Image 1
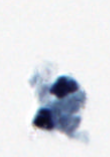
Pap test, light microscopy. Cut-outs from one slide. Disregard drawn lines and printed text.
Neutrophil(s).
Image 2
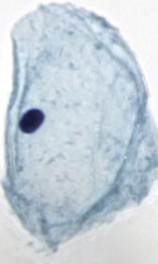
Intermediate squamous cell(s). Category: normal cellular component.
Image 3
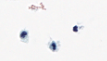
Read as neutrophil(s).